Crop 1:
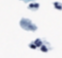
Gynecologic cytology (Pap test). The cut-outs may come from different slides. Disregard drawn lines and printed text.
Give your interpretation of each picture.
Seen here: Trichomonas vaginalis (category: organism).
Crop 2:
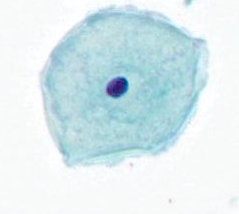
Superficial squamous cell(s). Category: normal cellular component.
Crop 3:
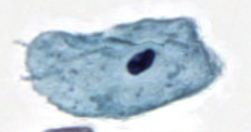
Interpretation: intermediate squamous cell(s).
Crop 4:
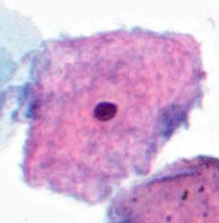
Gardnerella vaginalis (shift in flora suggestive of bacterial vaginosis). Category: organism.
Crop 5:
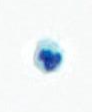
Polymorphonuclear neutrophil(s).
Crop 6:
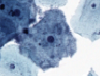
Gardnerella vaginalis (shift in flora suggestive of bacterial vaginosis). Category: organism.
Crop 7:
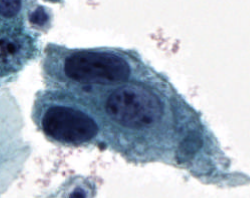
The finding here is low-grade squamous intraepithelial lesion (LSIL).
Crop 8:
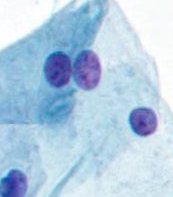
Seen here: intermediate squamous cell(s) (category: normal cellular component).